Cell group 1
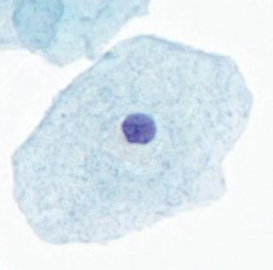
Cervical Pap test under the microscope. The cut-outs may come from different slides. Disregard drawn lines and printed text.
Finding: intermediate squamous cell(s)
Category: normal cellular component
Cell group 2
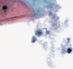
Finding: Trichomonas vaginalis
Category: organism
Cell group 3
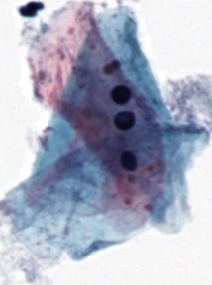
Finding: intermediate squamous cell(s)
Category: normal cellular component
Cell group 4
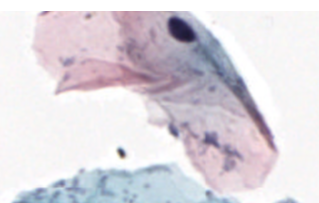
Finding: superficial squamous cell(s)
Category: normal cellular component
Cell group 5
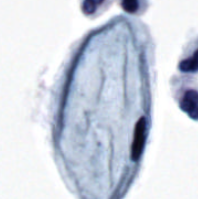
Finding: superficial squamous cell(s)
Category: normal cellular component